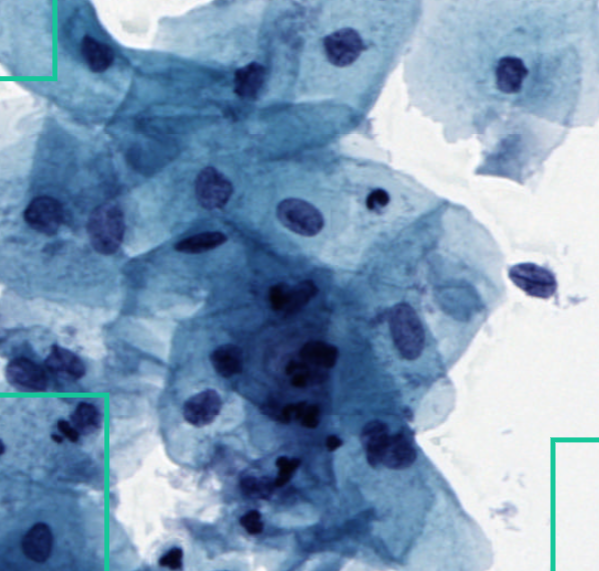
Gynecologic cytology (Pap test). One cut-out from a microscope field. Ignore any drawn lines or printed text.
Seen here: ASC-US (category: epithelial cell abnormality, squamous).